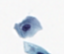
Cervical cytology, Papanicolaou stain.
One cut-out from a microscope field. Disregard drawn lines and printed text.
{"finding": "parabasal cell(s)", "category": "normal cellular component"}